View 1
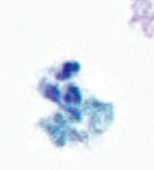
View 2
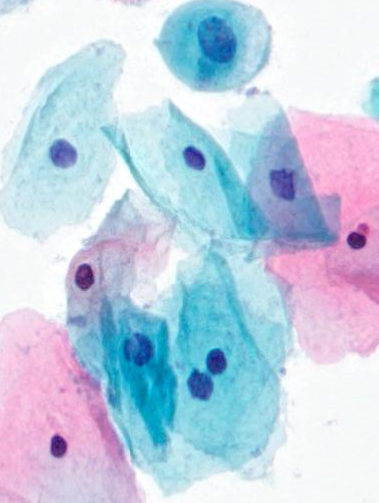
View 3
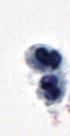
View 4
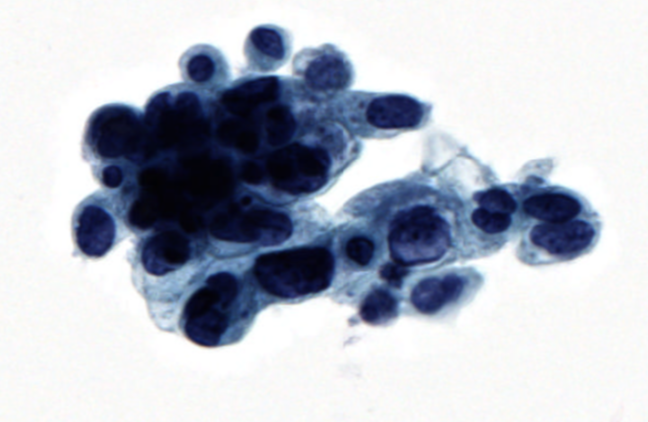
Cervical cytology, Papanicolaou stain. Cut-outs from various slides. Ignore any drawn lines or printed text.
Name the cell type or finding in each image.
View 1: polymorphonuclear neutrophil(s)
View 2: intermediate squamous cell(s)
View 3: polymorphonuclear neutrophil(s)
View 4: HSIL